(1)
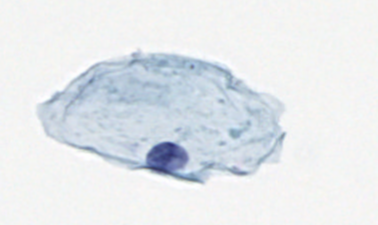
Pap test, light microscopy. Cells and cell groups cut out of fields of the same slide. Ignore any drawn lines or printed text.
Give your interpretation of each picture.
This shows intermediate squamous cell(s).
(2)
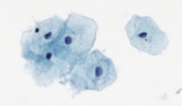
Seen here: intermediate squamous cell(s) (category: normal cellular component).
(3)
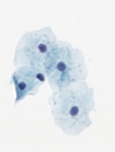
Intermediate squamous cell(s). Category: normal cellular component.
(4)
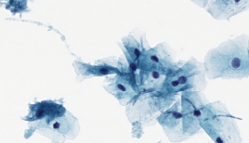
Fungal organisms morphologically consistent with Candida spp. Category: organism.
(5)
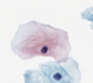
The finding here is superficial squamous cell(s).